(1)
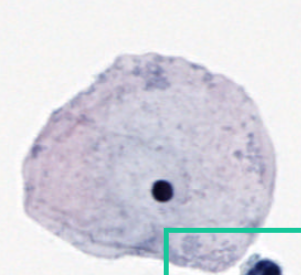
Gynecologic cytology (Pap test).
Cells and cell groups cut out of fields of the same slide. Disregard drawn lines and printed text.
{"finding": "superficial squamous cell(s)", "category": "normal cellular component"}
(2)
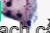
{"finding": "neutrophil(s)"}
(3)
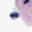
{"finding": "neutrophil(s)"}
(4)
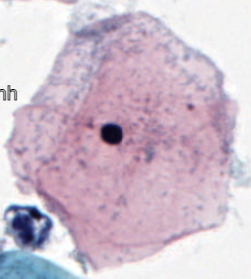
{"finding": "superficial squamous cell(s)", "category": "normal cellular component"}
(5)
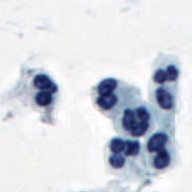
{"finding": "neutrophil(s)"}
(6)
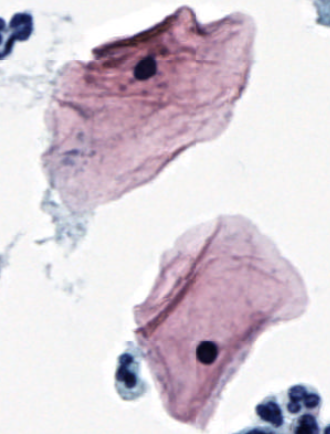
{"finding": "superficial squamous cell(s)", "category": "normal cellular component"}
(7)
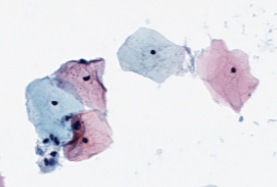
{"finding": "superficial squamous cell(s)", "category": "normal cellular component"}
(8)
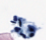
{"finding": "neutrophil(s)"}